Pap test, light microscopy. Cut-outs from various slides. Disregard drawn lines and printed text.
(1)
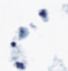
Finding: Trichomonas vaginalis
Category: organism
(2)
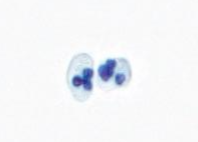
Finding: polymorphonuclear neutrophil(s)
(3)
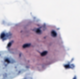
Finding: superficial squamous cell(s)
Category: normal cellular component
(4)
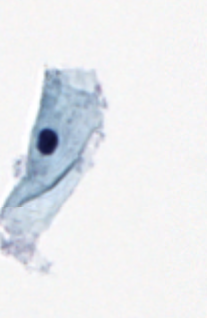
Finding: intermediate squamous cell(s)
Category: normal cellular component
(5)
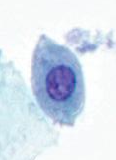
Finding: squamous metaplasia
Category: non-neoplastic finding